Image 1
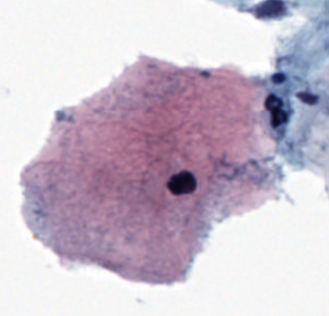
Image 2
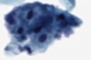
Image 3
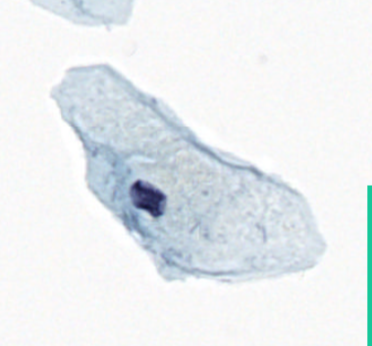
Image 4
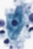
Cervical Pap test under the microscope.
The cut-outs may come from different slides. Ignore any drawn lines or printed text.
{"image_1": "superficial squamous cell(s)", "image_2": "Gardnerella vaginalis", "image_3": "intermediate squamous cell(s)", "image_4": "squamous metaplasia"}